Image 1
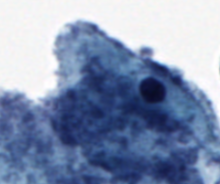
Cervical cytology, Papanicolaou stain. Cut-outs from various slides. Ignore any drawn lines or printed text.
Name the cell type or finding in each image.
The finding here is Gardnerella vaginalis.
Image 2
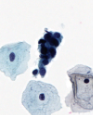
Seen here: endocervical cell(s) (category: normal cellular component).
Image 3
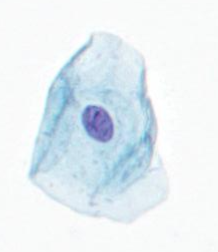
Intermediate squamous cell(s). Category: normal cellular component.
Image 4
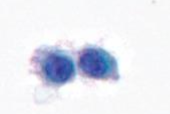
High-grade squamous intraepithelial lesion (HSIL). Category: epithelial cell abnormality, squamous.
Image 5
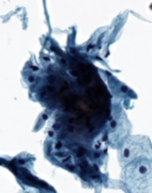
Squamous cell(s) with repair. Category: non-neoplastic finding.